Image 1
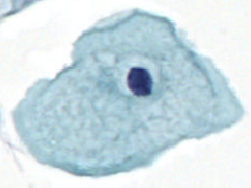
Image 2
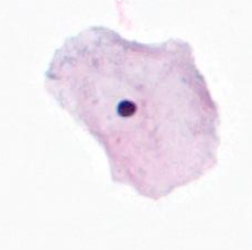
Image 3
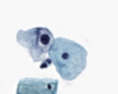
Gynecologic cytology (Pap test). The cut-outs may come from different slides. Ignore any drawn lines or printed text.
Image 1: superficial squamous cell(s)
Image 2: superficial squamous cell(s)
Image 3: LSIL